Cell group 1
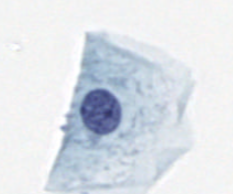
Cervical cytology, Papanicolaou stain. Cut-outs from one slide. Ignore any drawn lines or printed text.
Interpretation: intermediate squamous cell(s).
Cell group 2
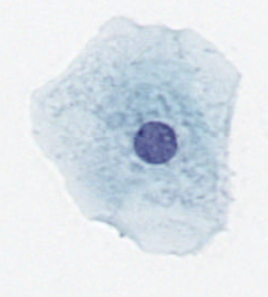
Read as intermediate squamous cell(s).
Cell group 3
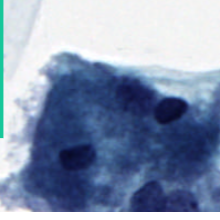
This shows superficial squamous cell(s).